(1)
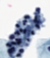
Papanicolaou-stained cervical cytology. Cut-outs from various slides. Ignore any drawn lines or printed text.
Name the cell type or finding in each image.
Read as neutrophil(s).
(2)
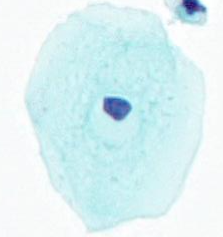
Superficial squamous cell(s).
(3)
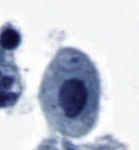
Squamous metaplasia.